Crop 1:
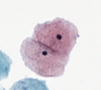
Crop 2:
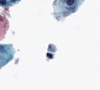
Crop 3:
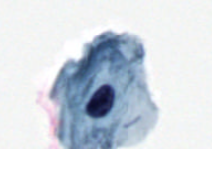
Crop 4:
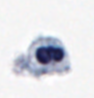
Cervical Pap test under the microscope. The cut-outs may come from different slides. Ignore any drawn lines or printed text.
Crop 1: superficial squamous cell(s)
Crop 2: Trichomonas vaginalis
Crop 3: intermediate squamous cell(s)
Crop 4: neutrophil(s)